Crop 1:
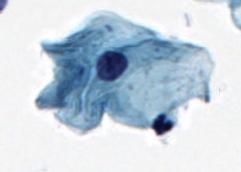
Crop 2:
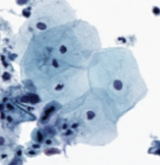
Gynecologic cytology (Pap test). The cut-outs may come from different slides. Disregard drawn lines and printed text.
Crop 1: intermediate squamous cell(s)
Crop 2: superficial squamous cell(s)